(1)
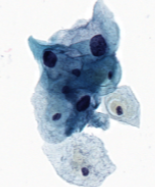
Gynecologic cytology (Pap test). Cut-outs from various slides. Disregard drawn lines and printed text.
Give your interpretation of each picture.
Interpretation: ASC-US.
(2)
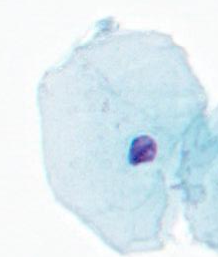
Seen here: intermediate squamous cell(s) (category: normal cellular component).
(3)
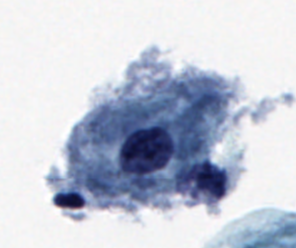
Gardnerella vaginalis.
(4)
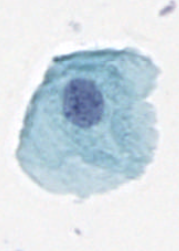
The finding here is intermediate squamous cell(s).
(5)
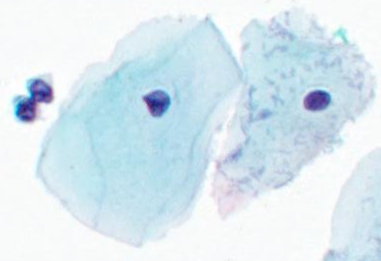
Interpretation: intermediate squamous cell(s).